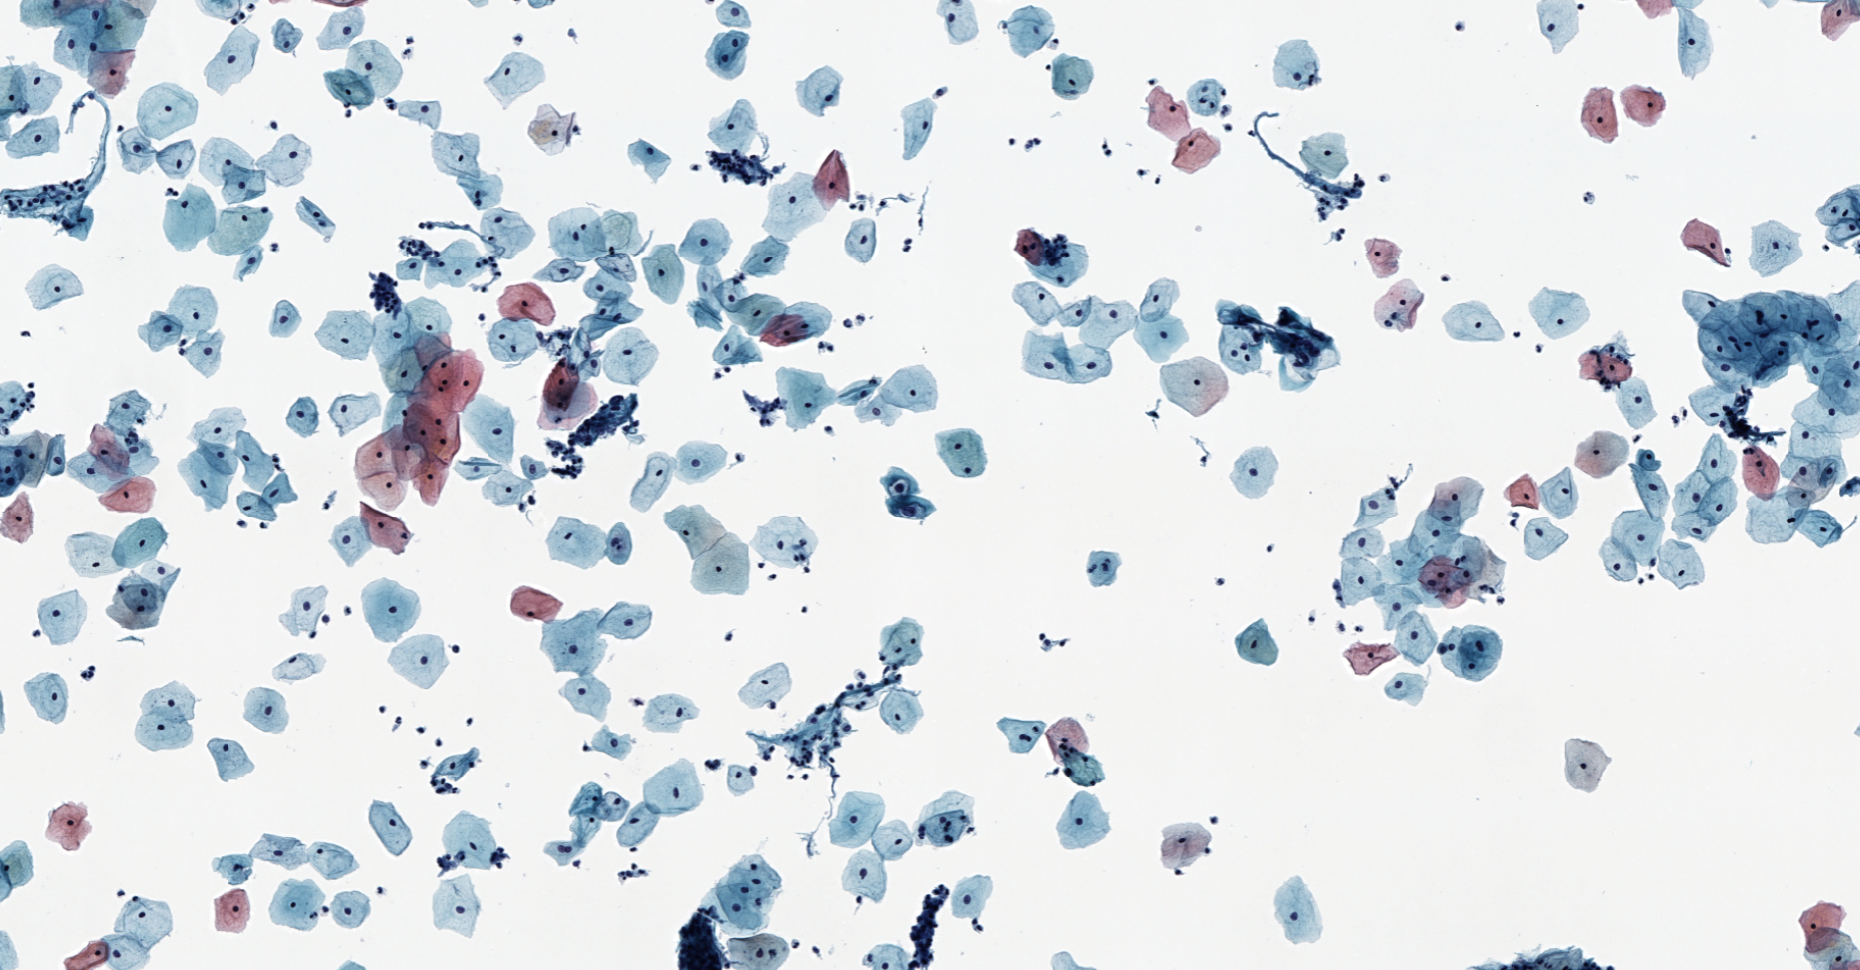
Papanicolaou-stained cervical cytology.
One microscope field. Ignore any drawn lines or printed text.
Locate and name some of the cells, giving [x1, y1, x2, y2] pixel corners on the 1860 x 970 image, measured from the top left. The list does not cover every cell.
1. Intermediate squamous cell(s): [983, 257, 1203, 384]